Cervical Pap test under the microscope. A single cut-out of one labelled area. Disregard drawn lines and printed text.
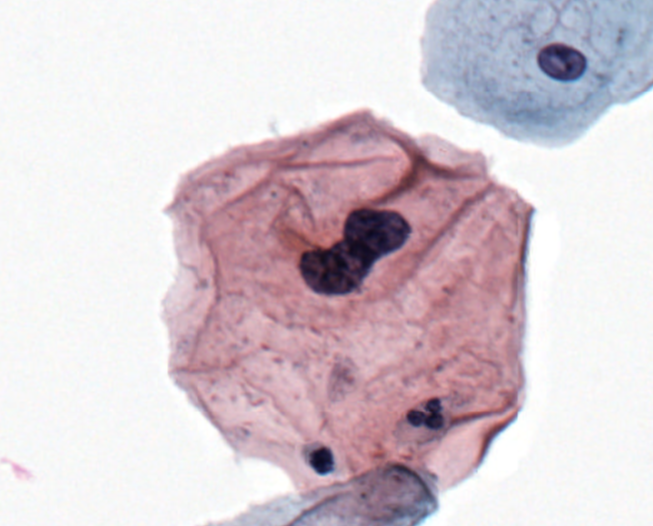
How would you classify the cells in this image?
The finding here is LSIL.